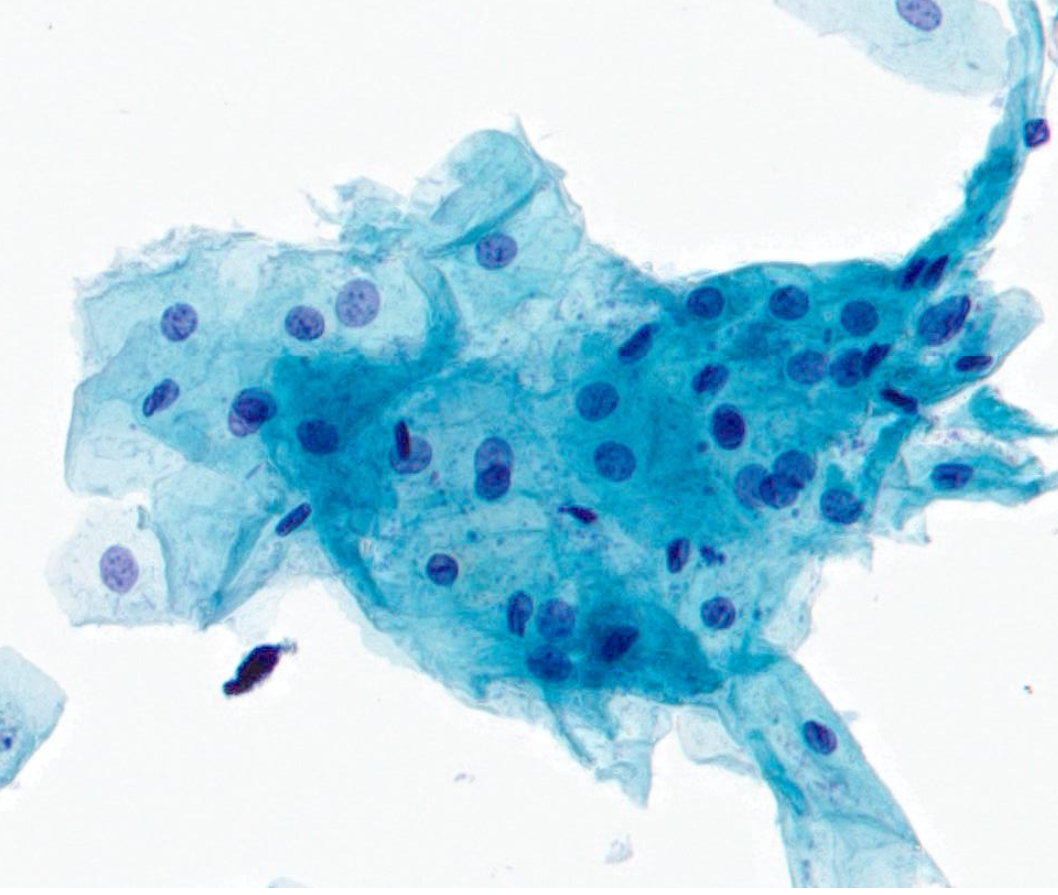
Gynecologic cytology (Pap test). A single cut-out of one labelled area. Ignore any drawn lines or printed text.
Read as intermediate squamous cell(s).